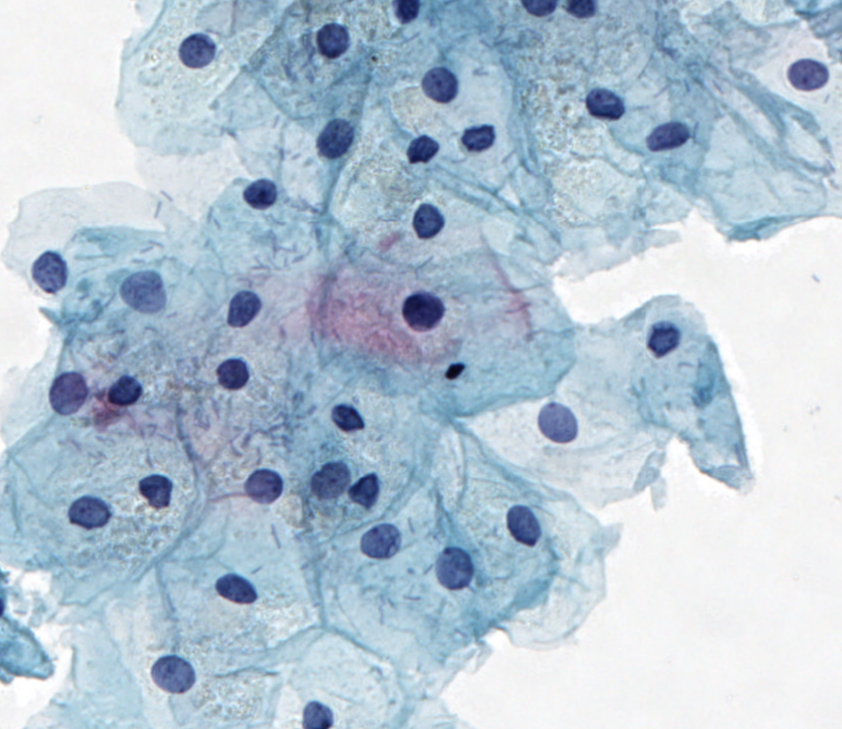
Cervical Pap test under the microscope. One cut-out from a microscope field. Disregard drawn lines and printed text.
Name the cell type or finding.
Interpretation: intermediate squamous cell(s).